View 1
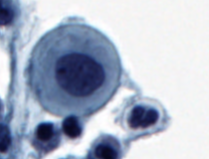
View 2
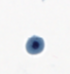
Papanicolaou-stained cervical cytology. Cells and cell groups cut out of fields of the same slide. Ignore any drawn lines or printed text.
View 1: squamous metaplasia
View 2: squamous metaplasia